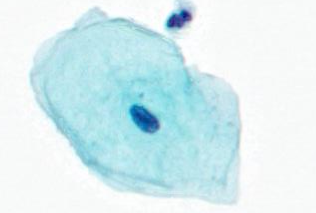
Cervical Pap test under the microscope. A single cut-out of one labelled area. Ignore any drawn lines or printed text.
Intermediate squamous cell(s).